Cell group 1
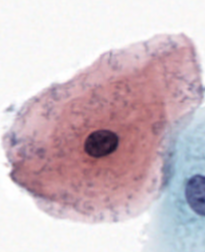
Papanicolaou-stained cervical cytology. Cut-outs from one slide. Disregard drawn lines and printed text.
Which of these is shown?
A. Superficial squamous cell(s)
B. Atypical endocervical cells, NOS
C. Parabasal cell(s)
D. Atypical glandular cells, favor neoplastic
A. Superficial squamous cell(s)
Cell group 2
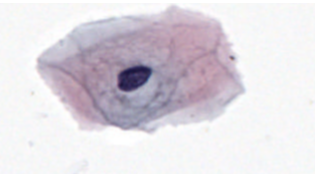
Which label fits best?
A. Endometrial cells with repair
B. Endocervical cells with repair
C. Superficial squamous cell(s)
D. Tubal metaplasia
C. Superficial squamous cell(s)